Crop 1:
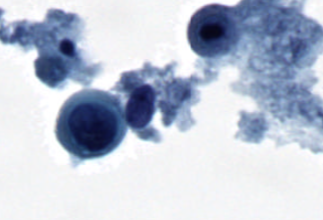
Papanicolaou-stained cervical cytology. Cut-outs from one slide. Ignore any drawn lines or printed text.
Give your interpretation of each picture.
Interpretation: ASC-H.
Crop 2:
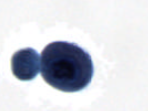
This shows basal cell(s).
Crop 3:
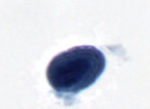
Basal cell(s).
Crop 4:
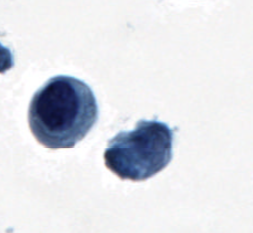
Interpretation: ASC-H.